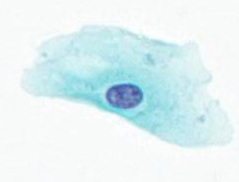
Cervical Pap test under the microscope.
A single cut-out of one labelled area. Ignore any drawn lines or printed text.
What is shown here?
The finding here is intermediate squamous cell(s).